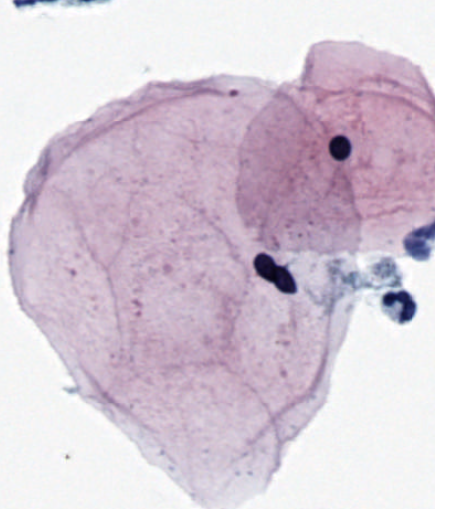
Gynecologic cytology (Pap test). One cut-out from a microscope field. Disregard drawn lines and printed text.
This shows superficial squamous cell(s).